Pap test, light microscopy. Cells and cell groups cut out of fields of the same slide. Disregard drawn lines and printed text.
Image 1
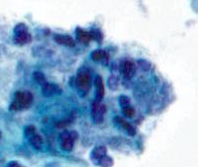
Interpretation: polymorphonuclear neutrophil(s).
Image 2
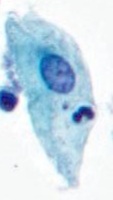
This shows intermediate squamous cell(s).
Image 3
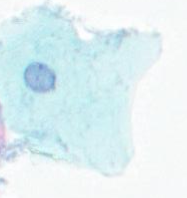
Intermediate squamous cell(s). Category: normal cellular component.
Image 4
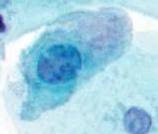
Atypical squamous cells of undetermined significance (ASC-US).
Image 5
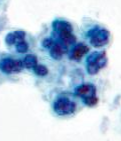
This shows polymorphonuclear neutrophil(s).
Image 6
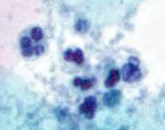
This shows polymorphonuclear neutrophil(s).
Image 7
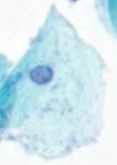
Read as intermediate squamous cell(s).
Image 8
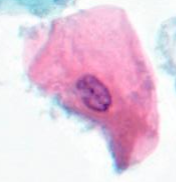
Interpretation: keratotic change.